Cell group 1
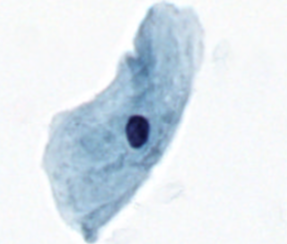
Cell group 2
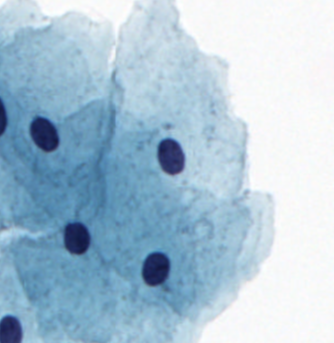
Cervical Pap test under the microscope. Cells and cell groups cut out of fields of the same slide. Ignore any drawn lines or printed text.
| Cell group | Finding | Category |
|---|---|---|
| 1 | superficial squamous cell(s) | normal cellular component |
| 2 | intermediate squamous cell(s) | normal cellular component |